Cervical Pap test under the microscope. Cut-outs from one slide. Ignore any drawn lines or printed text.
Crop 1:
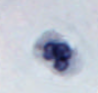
{"finding": "neutrophil(s)"}
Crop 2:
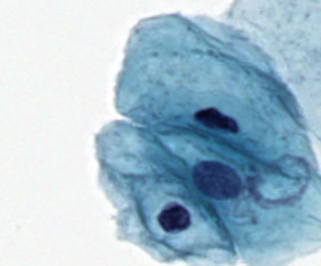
{"finding": "intermediate squamous cell(s)", "category": "normal cellular component"}
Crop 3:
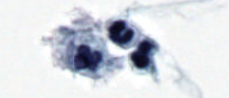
{"finding": "neutrophil(s)"}
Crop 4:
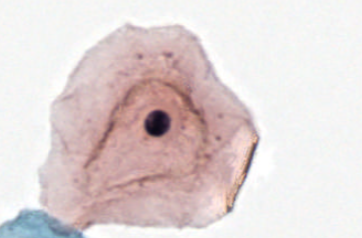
{"finding": "superficial squamous cell(s)", "category": "normal cellular component"}
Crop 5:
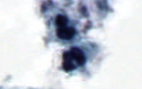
{"finding": "neutrophil(s)"}
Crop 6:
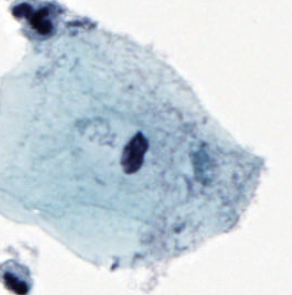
{"finding": "intermediate squamous cell(s)", "category": "normal cellular component"}
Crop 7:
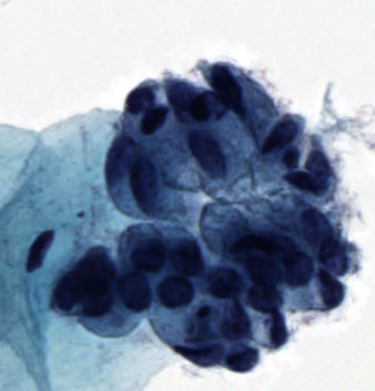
{"finding": "endocervical cell(s)", "category": "normal cellular component"}
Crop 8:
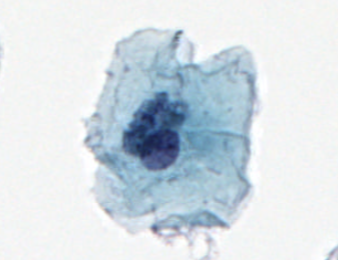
{"finding": "intermediate squamous cell(s)", "category": "normal cellular component"}